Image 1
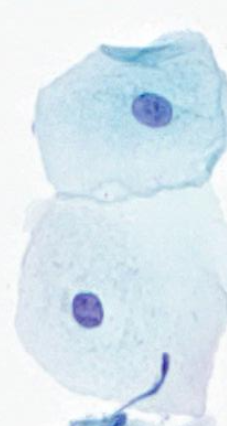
Cervical cytology, Papanicolaou stain.
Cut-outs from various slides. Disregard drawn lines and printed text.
Intermediate squamous cell(s). Category: normal cellular component.
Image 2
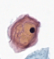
This shows superficial squamous cell(s).
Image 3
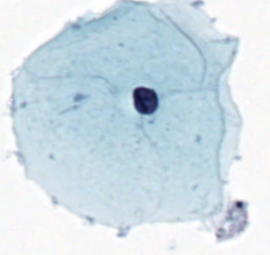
Read as superficial squamous cell(s).
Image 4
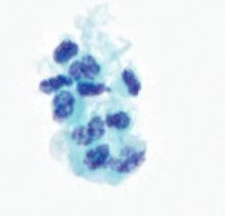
This shows neutrophil(s).
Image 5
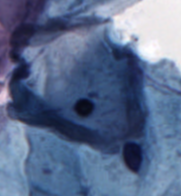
Seen here: intermediate squamous cell(s) (category: normal cellular component).
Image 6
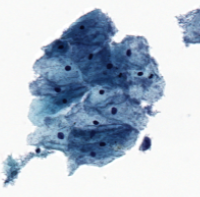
The finding here is shift in flora suggestive of bacterial vaginosis.
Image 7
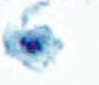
This shows neutrophil(s).
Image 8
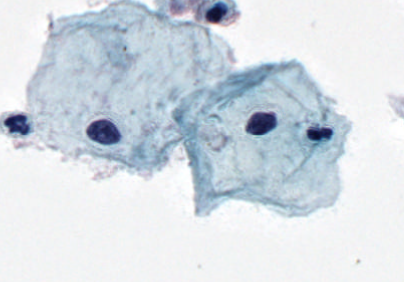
Intermediate squamous cell(s). Category: normal cellular component.